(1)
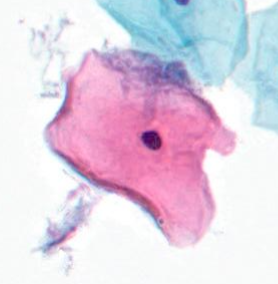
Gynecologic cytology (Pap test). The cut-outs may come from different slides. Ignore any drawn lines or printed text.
Interpretation: superficial squamous cell(s).
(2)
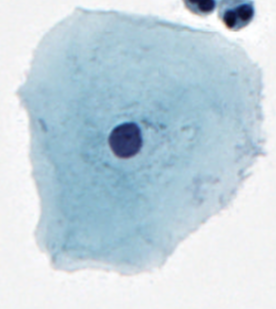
This shows intermediate squamous cell(s).
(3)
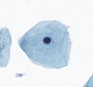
The finding here is intermediate squamous cell(s).
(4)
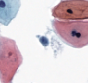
Trichomonas vaginalis.
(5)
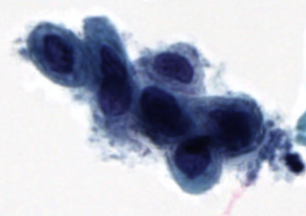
The finding here is squamous metaplasia.
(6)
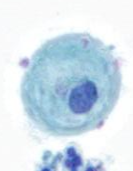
This shows intermediate squamous cell(s).
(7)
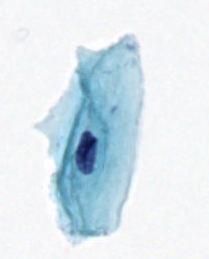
Intermediate squamous cell(s).
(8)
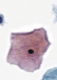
The finding here is superficial squamous cell(s).